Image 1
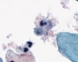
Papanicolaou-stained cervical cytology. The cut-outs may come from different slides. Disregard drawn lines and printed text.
Trichomonas vaginalis. Category: organism.
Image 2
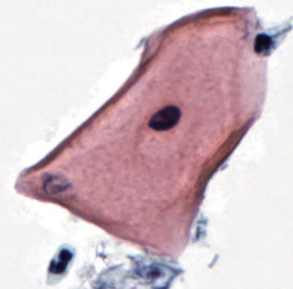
Superficial squamous cell(s). Category: normal cellular component.
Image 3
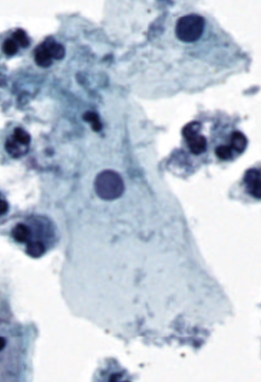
Read as intermediate squamous cell(s).
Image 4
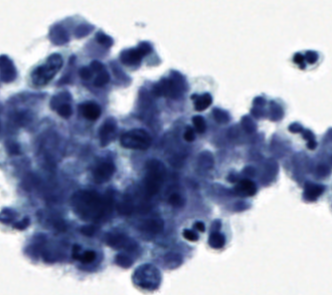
Read as polymorphonuclear neutrophil(s).
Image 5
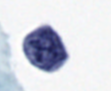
Interpretation: lymphocyte(s).
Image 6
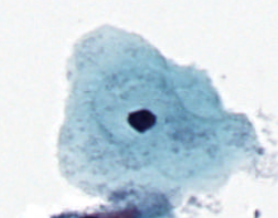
Read as superficial squamous cell(s).